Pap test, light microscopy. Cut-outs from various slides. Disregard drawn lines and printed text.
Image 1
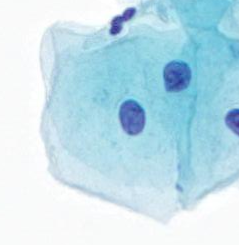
{"finding": "intermediate squamous cell(s)", "category": "normal cellular component"}
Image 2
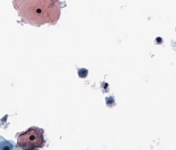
{"finding": "Trichomonas vaginalis", "category": "organism"}
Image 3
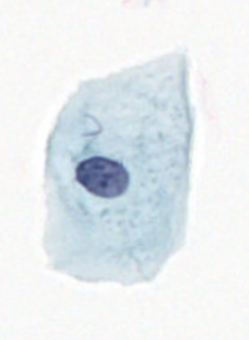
{"finding": "intermediate squamous cell(s)", "category": "normal cellular component"}
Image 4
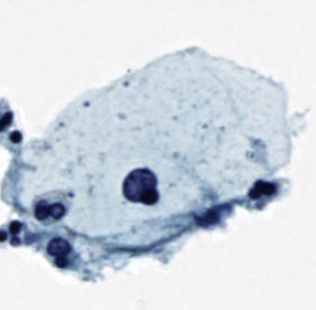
{"finding": "intermediate squamous cell(s)", "category": "normal cellular component"}